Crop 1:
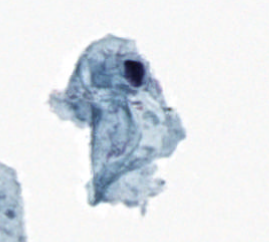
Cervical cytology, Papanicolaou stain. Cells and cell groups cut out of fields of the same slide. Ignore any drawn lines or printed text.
{"finding": "superficial squamous cell(s)", "category": "normal cellular component"}
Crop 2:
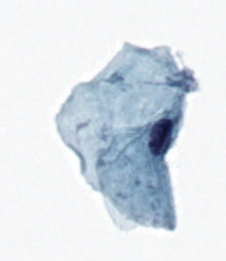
{"finding": "superficial squamous cell(s)", "category": "normal cellular component"}
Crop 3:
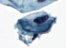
{"finding": "ASC-US", "category": "epithelial cell abnormality, squamous"}
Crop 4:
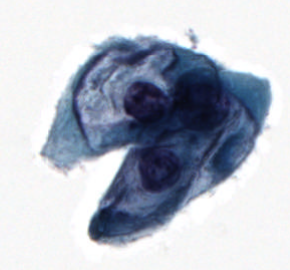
{"finding": "LSIL", "category": "epithelial cell abnormality, squamous"}
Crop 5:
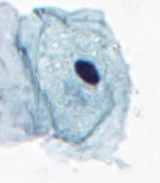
{"finding": "intermediate squamous cell(s)", "category": "normal cellular component"}
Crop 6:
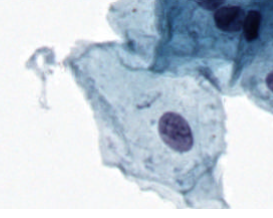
{"finding": "intermediate squamous cell(s)", "category": "normal cellular component"}
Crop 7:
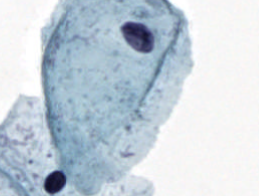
{"finding": "intermediate squamous cell(s)", "category": "normal cellular component"}
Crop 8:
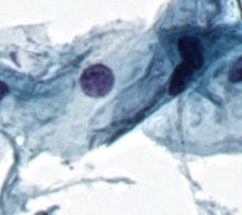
{"finding": "intermediate squamous cell(s)", "category": "normal cellular component"}